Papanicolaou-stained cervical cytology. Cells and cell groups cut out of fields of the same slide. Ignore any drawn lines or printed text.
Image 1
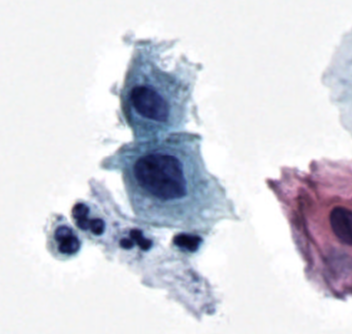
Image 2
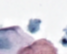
Image 1: ASC-US
Image 2: Trichomonas vaginalis